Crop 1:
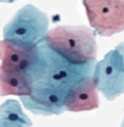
Cervical cytology, Papanicolaou stain.
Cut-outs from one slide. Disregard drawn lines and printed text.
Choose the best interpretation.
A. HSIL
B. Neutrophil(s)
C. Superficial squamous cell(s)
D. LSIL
C. Superficial squamous cell(s)
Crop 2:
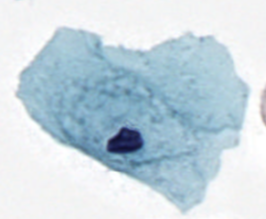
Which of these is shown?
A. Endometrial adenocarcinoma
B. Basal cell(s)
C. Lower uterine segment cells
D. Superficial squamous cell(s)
D. Superficial squamous cell(s)
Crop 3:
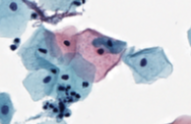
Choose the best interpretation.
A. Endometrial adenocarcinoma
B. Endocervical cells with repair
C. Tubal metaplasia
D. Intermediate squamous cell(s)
D. Intermediate squamous cell(s)